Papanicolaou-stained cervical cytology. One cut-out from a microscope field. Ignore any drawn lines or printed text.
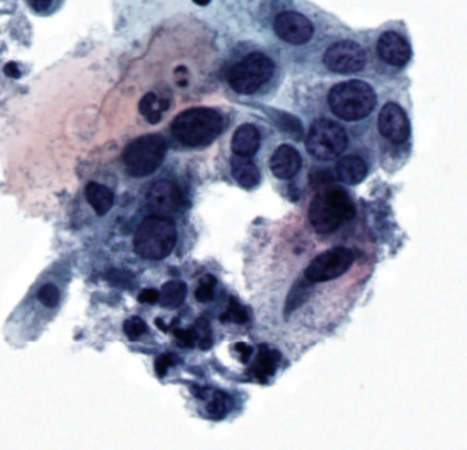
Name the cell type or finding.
Interpretation: HSIL.